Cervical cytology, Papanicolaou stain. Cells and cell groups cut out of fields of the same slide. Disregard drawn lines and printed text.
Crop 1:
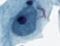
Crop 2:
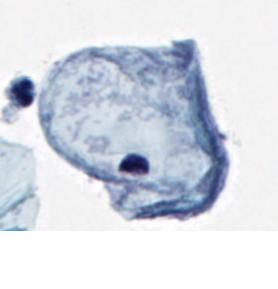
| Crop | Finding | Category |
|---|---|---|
| 1 | squamous metaplasia | non-neoplastic finding |
| 2 | superficial squamous cell(s) | normal cellular component |